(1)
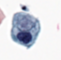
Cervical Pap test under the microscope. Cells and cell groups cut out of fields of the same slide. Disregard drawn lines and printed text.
This shows LSIL.
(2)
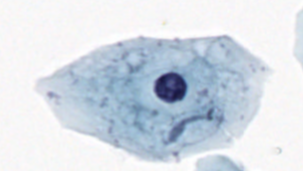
Intermediate squamous cell(s).
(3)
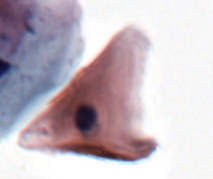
Superficial squamous cell(s).
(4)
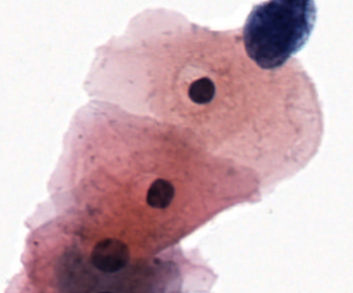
The finding here is superficial squamous cell(s).
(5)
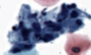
Endocervical glandular cell(s). Category: normal cellular component.